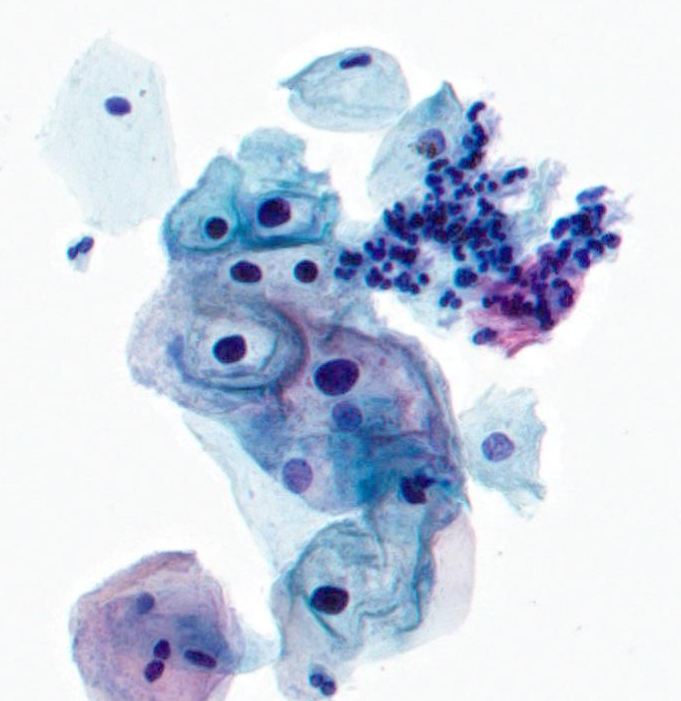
Papanicolaou-stained cervical cytology.
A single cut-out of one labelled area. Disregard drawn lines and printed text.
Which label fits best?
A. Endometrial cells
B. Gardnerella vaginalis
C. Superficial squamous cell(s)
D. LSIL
D. LSIL